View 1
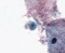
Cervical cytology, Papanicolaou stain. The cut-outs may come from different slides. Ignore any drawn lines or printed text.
Trichomonas vaginalis.
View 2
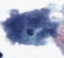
Seen here: shift in flora suggestive of bacterial vaginosis (category: organism).